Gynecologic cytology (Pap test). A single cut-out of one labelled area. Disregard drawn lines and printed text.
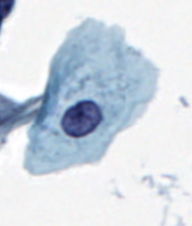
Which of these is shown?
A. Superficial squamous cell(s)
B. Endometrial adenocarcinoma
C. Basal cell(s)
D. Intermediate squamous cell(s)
D. Intermediate squamous cell(s)